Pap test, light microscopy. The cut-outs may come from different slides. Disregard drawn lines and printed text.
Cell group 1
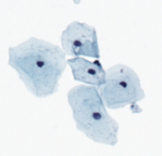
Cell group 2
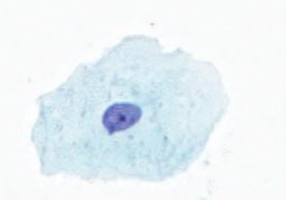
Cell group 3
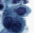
Cell group 1: superficial squamous cell(s)
Cell group 2: intermediate squamous cell(s)
Cell group 3: parabasal cell(s)